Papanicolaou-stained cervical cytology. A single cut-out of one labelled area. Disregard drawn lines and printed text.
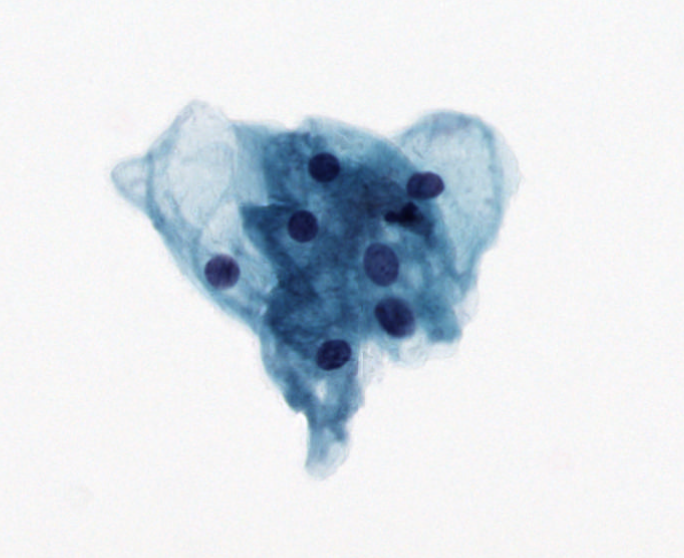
Read as intermediate squamous cell(s).